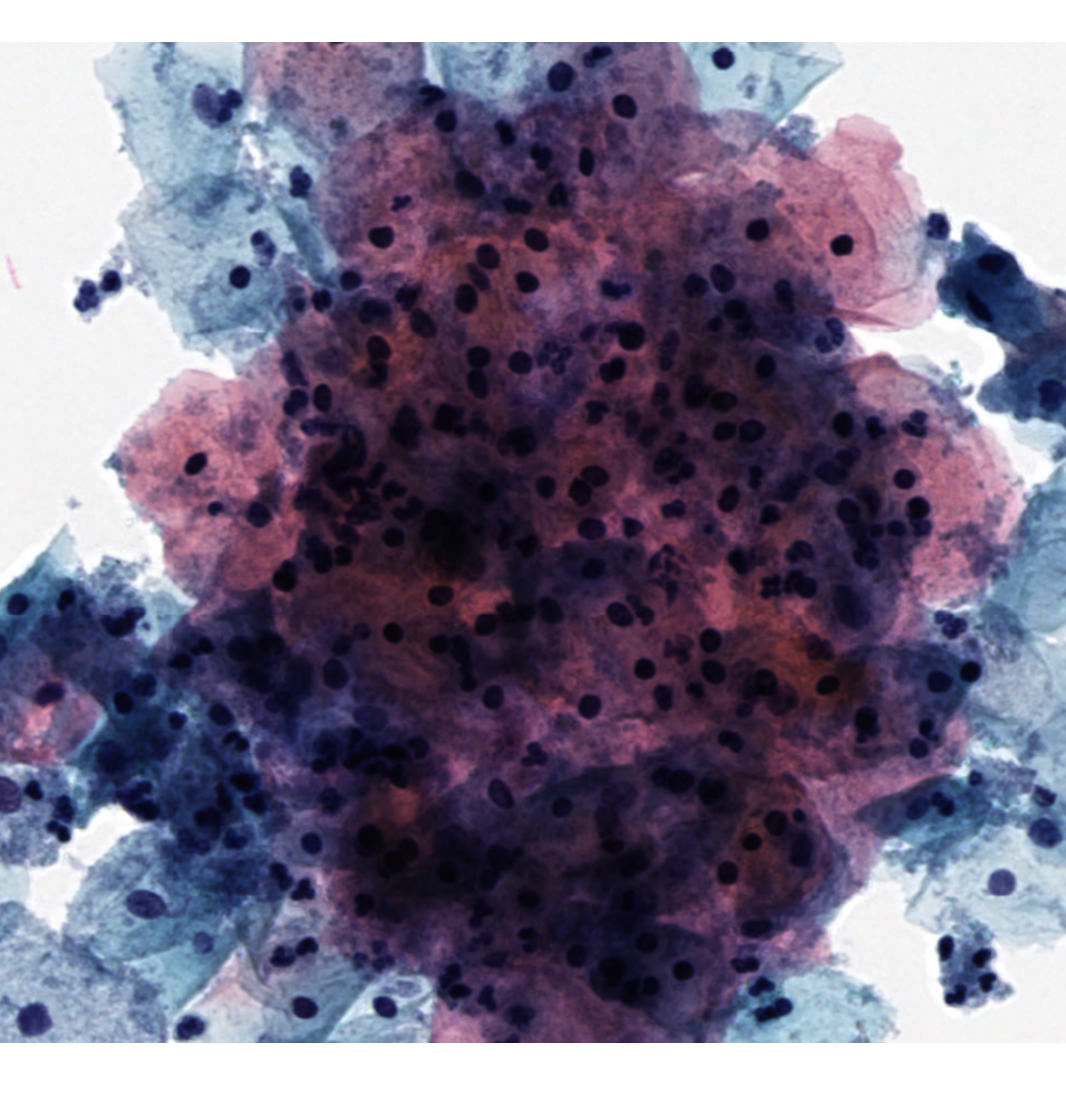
Cervical cytology, Papanicolaou stain.
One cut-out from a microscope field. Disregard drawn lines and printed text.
This shows shift in flora suggestive of bacterial vaginosis.